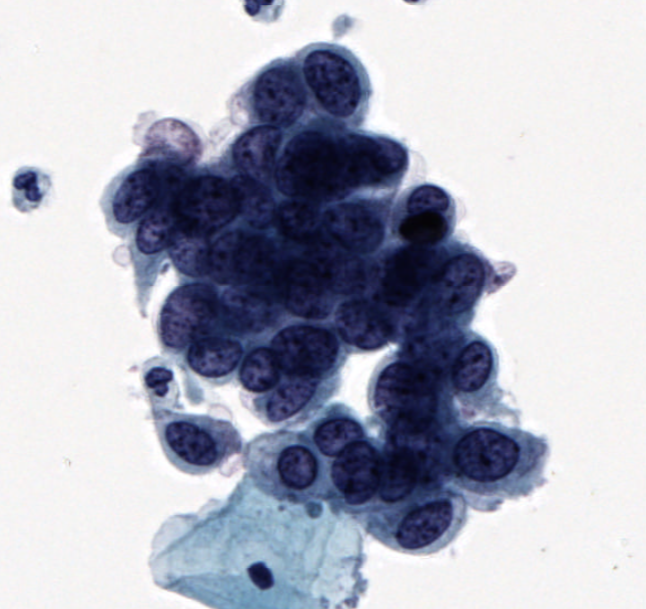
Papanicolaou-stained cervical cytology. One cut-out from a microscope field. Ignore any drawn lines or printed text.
Finding: HSIL
Category: epithelial cell abnormality, squamous